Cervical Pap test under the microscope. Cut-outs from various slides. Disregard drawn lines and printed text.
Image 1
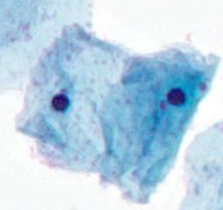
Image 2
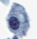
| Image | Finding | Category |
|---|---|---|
| 1 | superficial squamous cell(s) | normal cellular component |
| 2 | ASC-US | epithelial cell abnormality, squamous |